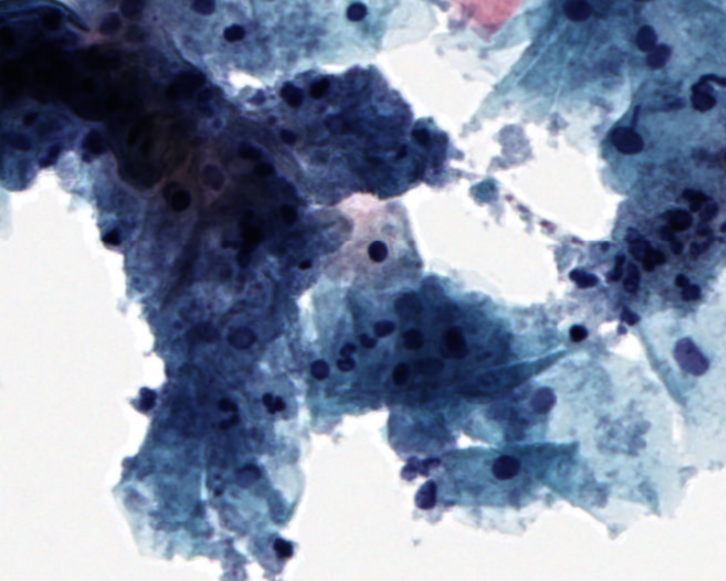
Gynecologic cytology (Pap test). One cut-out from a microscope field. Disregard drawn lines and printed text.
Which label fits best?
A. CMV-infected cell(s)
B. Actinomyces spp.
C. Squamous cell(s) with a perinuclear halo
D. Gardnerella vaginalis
D. Gardnerella vaginalis